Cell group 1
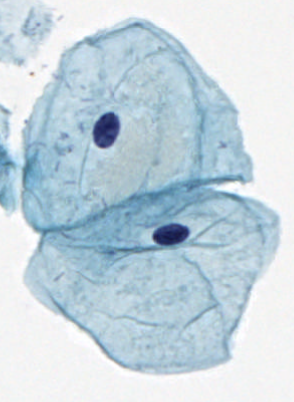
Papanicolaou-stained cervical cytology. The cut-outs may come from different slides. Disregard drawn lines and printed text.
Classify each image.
Superficial squamous cell(s).
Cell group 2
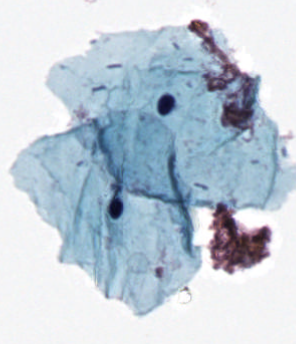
Intermediate squamous cell(s).
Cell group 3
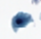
The finding here is squamous metaplasia.
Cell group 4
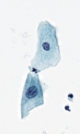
Seen here: intermediate squamous cell(s) (category: normal cellular component).